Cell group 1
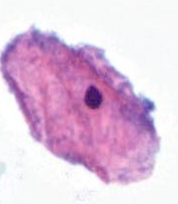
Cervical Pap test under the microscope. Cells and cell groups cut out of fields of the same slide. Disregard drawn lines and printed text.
{"finding": "superficial squamous cell(s)", "category": "normal cellular component"}
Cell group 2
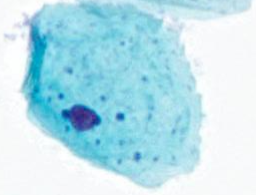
{"finding": "intermediate squamous cell(s)", "category": "normal cellular component"}
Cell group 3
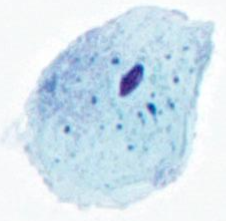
{"finding": "superficial squamous cell(s)", "category": "normal cellular component"}
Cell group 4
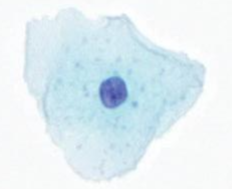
{"finding": "intermediate squamous cell(s)", "category": "normal cellular component"}
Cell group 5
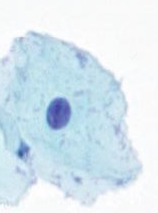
{"finding": "intermediate squamous cell(s)", "category": "normal cellular component"}
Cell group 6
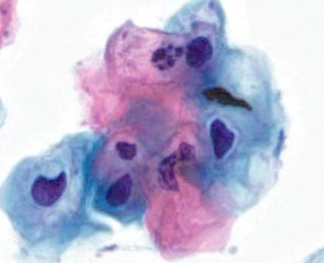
{"finding": "LSIL", "category": "epithelial cell abnormality, squamous"}